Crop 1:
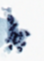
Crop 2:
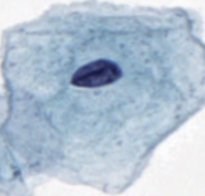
Cervical cytology, Papanicolaou stain.
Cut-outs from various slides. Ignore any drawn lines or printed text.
Crop 1: polymorphonuclear neutrophil(s)
Crop 2: intermediate squamous cell(s)